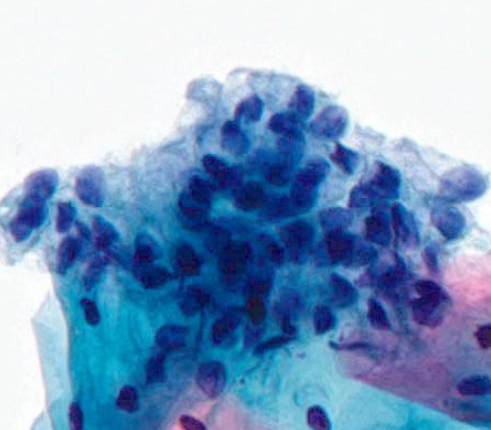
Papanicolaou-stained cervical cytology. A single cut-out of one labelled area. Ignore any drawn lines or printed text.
Interpretation: endocervical cell(s).